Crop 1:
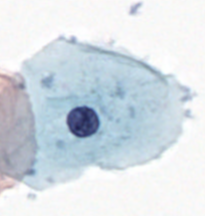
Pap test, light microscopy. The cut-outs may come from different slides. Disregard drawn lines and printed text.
Intermediate squamous cell(s).
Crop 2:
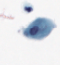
Squamous metaplasia.
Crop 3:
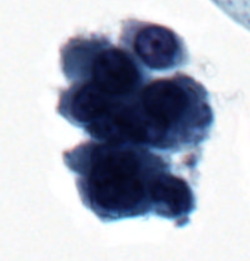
Seen here: endocervical cell(s) (category: normal cellular component).